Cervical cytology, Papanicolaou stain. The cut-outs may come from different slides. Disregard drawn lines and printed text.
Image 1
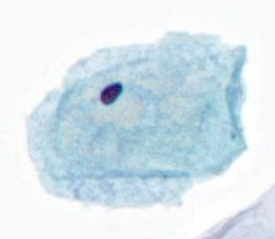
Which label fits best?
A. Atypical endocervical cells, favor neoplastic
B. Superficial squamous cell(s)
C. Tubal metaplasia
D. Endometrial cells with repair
B. Superficial squamous cell(s)
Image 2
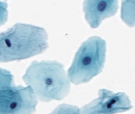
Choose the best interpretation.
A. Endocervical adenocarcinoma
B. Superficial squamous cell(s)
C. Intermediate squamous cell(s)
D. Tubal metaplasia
C. Intermediate squamous cell(s)
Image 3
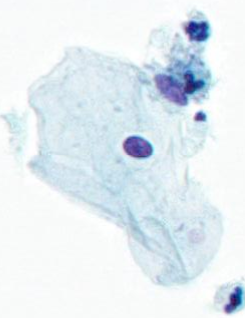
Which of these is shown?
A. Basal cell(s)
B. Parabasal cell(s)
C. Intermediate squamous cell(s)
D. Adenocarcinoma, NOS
C. Intermediate squamous cell(s)